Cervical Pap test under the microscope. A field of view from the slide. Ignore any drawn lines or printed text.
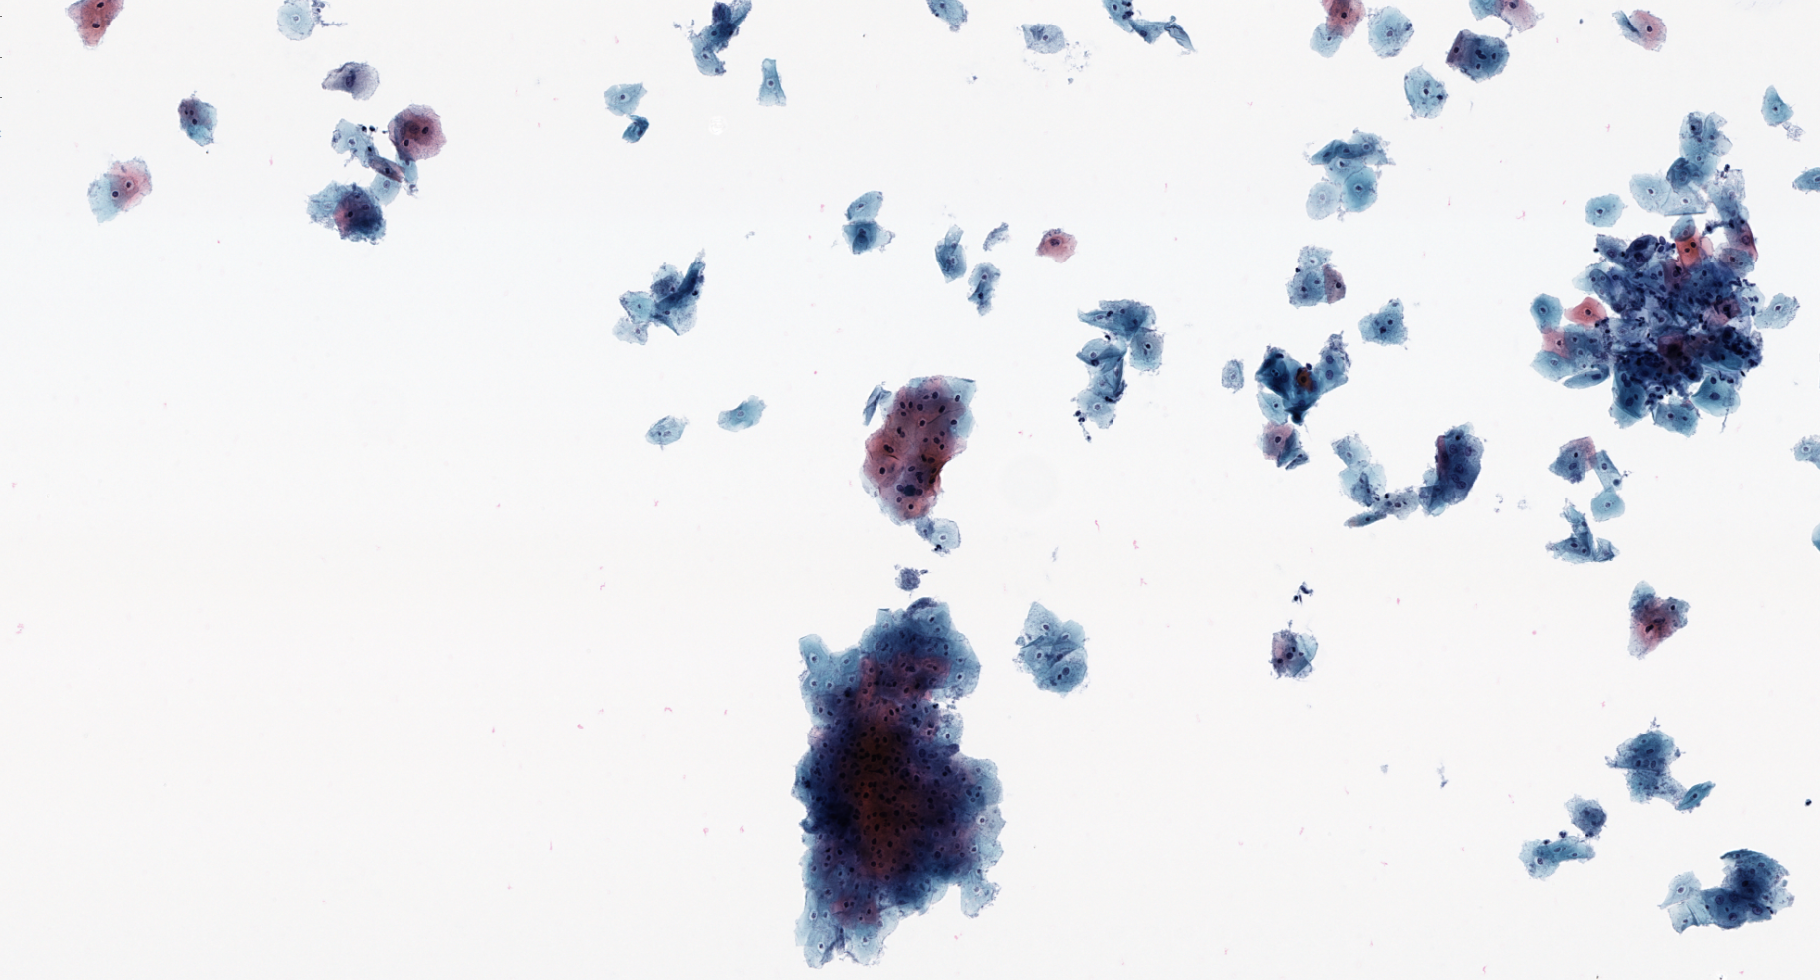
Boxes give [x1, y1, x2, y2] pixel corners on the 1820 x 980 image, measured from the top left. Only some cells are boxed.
1. Squamous cell(s) with a perinuclear halo: [58, 135, 208, 239]
2. Squamous cell(s) with a perinuclear halo: [525, 28, 716, 167]
3. Squamous cell(s) with a perinuclear halo: [958, 552, 1157, 738]
4. Squamous cell(s) with a perinuclear halo: [1347, 30, 1507, 162]